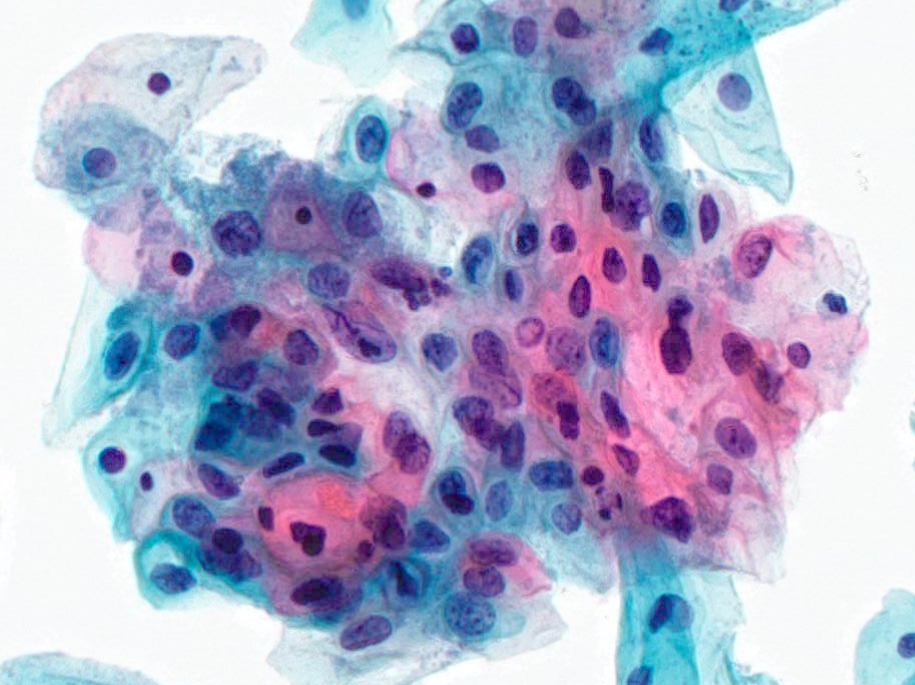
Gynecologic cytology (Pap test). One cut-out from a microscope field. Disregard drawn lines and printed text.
Read as HSIL.